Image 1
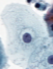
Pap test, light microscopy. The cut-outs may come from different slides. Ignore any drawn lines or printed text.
This shows intermediate squamous cell(s).
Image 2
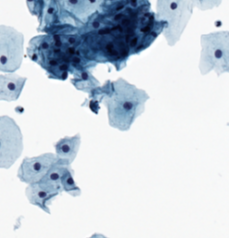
This shows intermediate squamous cell(s).
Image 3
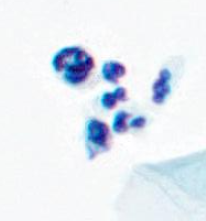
Read as neutrophil(s).
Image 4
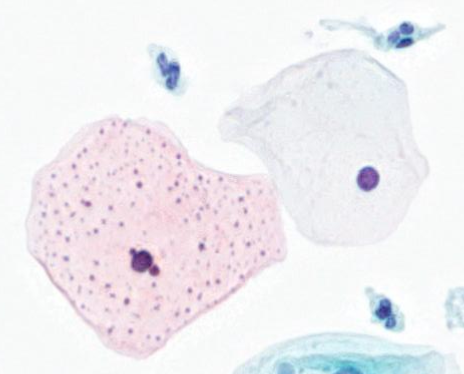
Superficial squamous cell(s). Category: normal cellular component.
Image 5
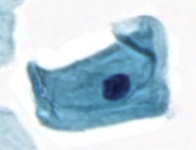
Seen here: intermediate squamous cell(s) (category: normal cellular component).